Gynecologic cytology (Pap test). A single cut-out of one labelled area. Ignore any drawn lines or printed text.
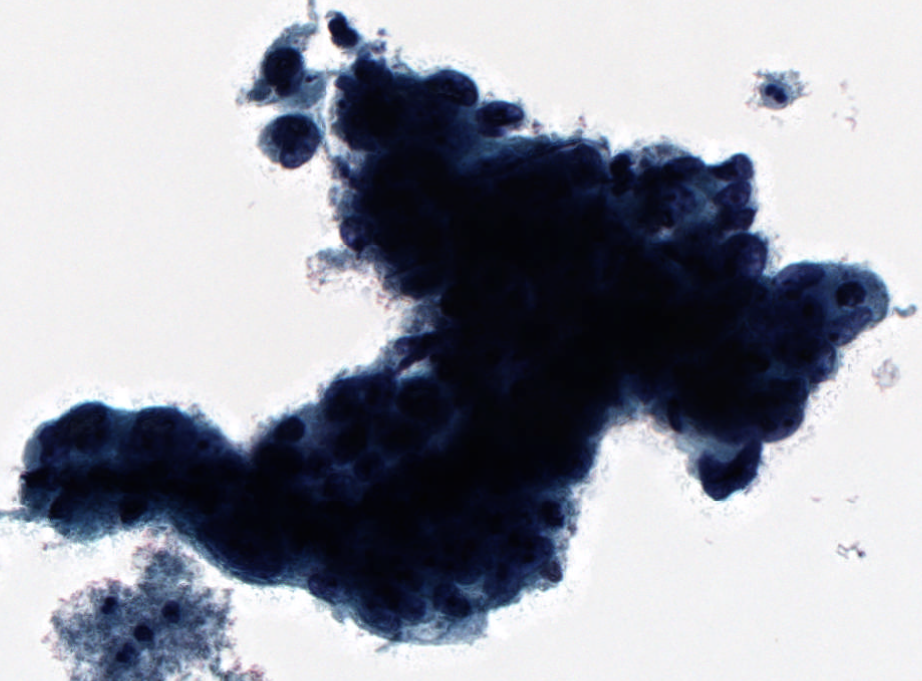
Finding: atypical glandular cells, not otherwise specified (AGC-NOS)
Category: epithelial cell abnormality, glandular